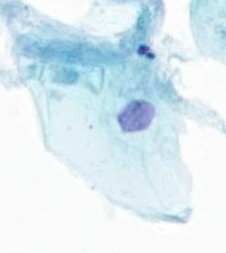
Cervical cytology, Papanicolaou stain.
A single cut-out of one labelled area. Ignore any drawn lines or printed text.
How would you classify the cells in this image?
The finding here is intermediate squamous cell(s).